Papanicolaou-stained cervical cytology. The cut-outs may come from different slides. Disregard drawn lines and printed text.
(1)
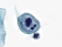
Interpretation: parabasal cell(s).
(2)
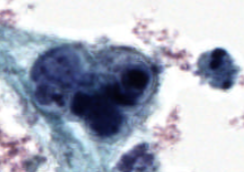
This shows endocervical adenocarcinoma.
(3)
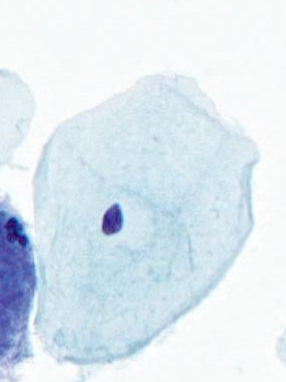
Superficial squamous cell(s).
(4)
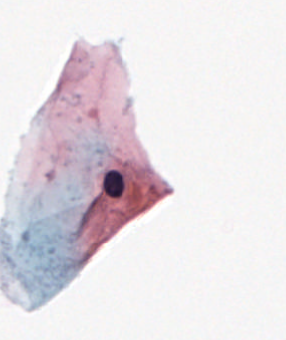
Seen here: superficial squamous cell(s) (category: normal cellular component).
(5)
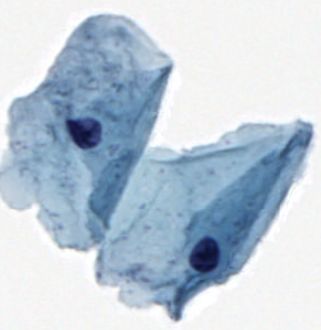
This shows intermediate squamous cell(s).
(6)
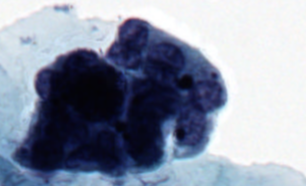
Seen here: endocervical glandular cell(s) (category: normal cellular component).
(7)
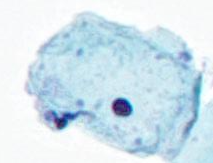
Seen here: superficial squamous cell(s) (category: normal cellular component).
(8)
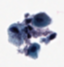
Interpretation: squamous metaplasia.